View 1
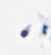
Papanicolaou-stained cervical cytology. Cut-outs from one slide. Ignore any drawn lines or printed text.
This shows endocervical cell(s).
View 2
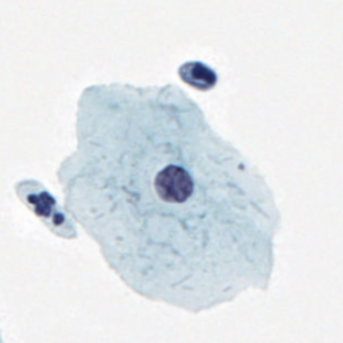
This shows intermediate squamous cell(s).
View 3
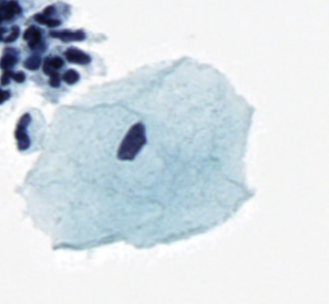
Seen here: superficial squamous cell(s) (category: normal cellular component).
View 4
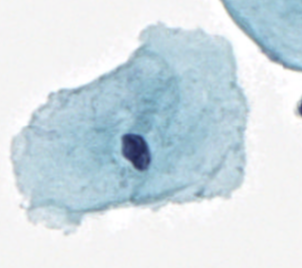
This shows intermediate squamous cell(s).
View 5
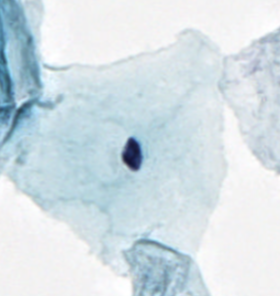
Interpretation: superficial squamous cell(s).
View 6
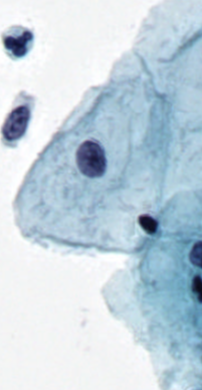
Intermediate squamous cell(s).
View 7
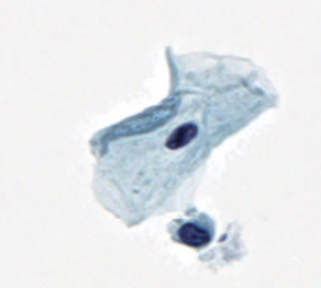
Seen here: superficial squamous cell(s) (category: normal cellular component).
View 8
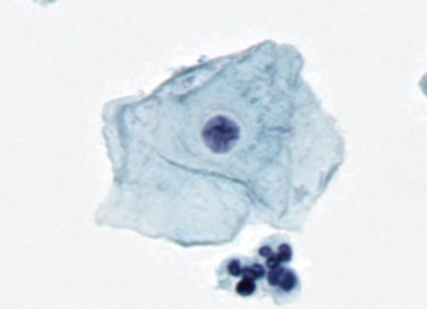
Intermediate squamous cell(s). Category: normal cellular component.